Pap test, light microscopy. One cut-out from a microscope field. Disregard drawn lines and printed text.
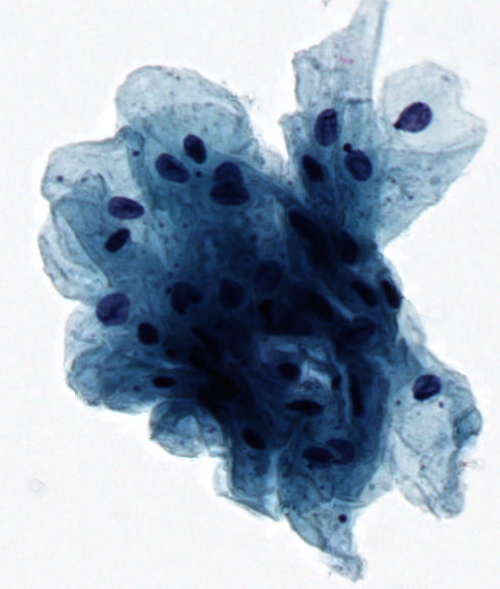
Intermediate squamous cell(s).